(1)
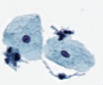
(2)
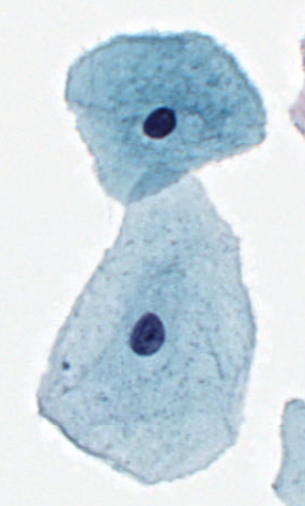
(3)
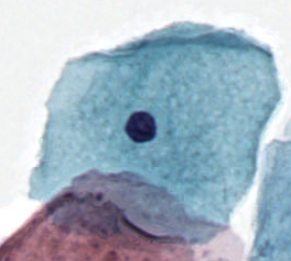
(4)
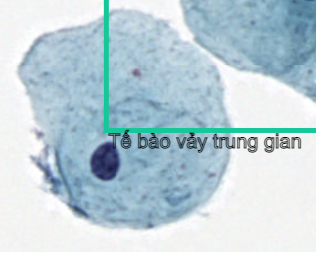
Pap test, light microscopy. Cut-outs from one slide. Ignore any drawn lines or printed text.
Image 1: intermediate squamous cell(s)
Image 2: intermediate squamous cell(s)
Image 3: intermediate squamous cell(s)
Image 4: intermediate squamous cell(s)